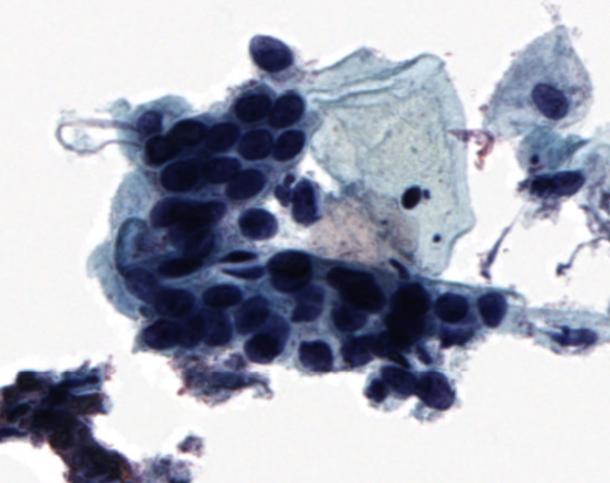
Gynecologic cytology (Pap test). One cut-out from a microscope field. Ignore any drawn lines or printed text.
Finding: atypical squamous cells, cannot exclude HSIL (ASC-H)
Category: epithelial cell abnormality, squamous